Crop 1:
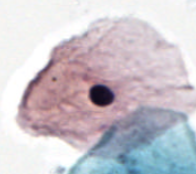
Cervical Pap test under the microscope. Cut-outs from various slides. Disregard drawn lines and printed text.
Finding: superficial squamous cell(s)
Category: normal cellular component
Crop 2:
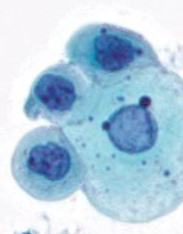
Finding: ASC-H
Category: epithelial cell abnormality, squamous
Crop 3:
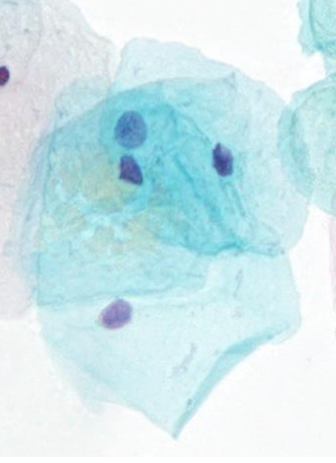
Finding: intermediate squamous cell(s)
Category: normal cellular component
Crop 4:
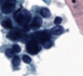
Finding: endometrial cells
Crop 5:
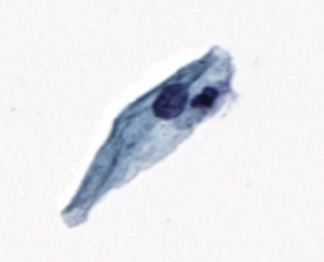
Finding: intermediate squamous cell(s)
Category: normal cellular component
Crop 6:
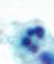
Finding: neutrophil(s)